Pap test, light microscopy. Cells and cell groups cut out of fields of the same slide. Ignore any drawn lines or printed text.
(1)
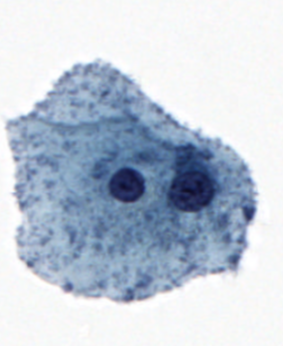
Finding: Gardnerella vaginalis
Category: organism
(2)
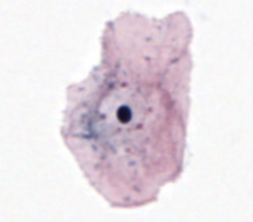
Finding: superficial squamous cell(s)
Category: normal cellular component
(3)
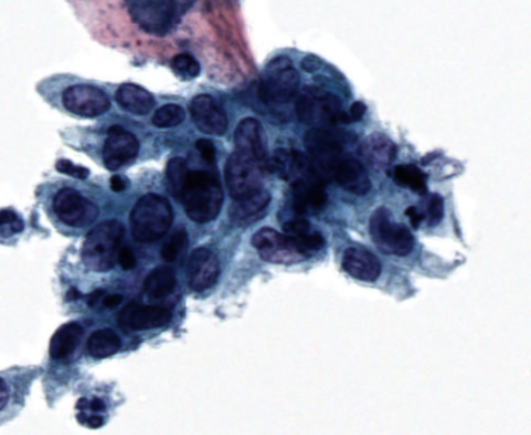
Finding: high-grade squamous intraepithelial lesion (HSIL)
Category: epithelial cell abnormality, squamous
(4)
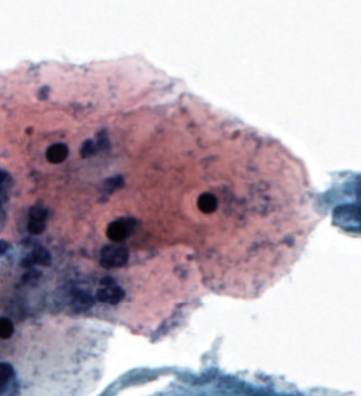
Finding: superficial squamous cell(s)
Category: normal cellular component
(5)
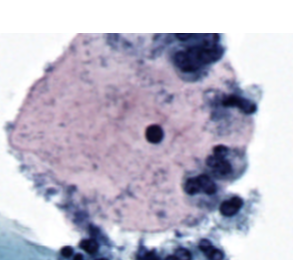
Finding: superficial squamous cell(s)
Category: normal cellular component